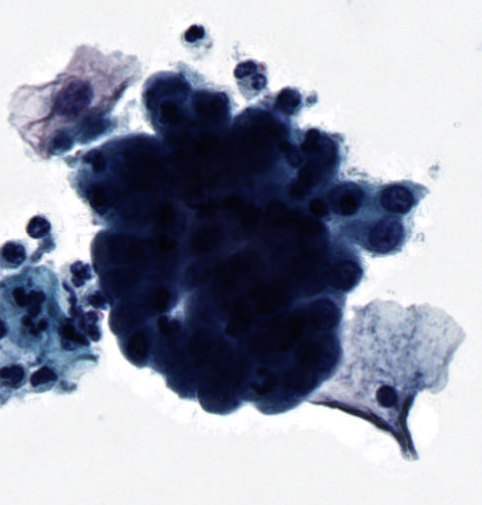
Cervical cytology, Papanicolaou stain.
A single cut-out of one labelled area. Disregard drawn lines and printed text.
Interpretation: endometrial cells.